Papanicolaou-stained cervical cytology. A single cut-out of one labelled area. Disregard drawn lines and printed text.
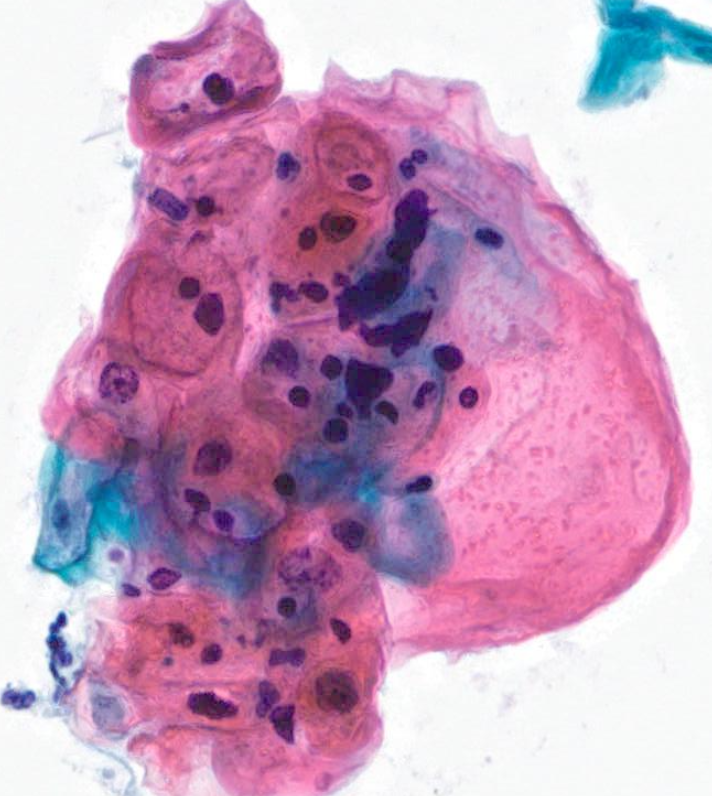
Finding: LSIL
Category: epithelial cell abnormality, squamous